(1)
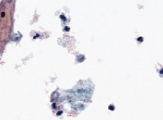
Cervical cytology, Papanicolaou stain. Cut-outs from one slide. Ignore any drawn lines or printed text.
{"finding": "Trichomonas vaginalis", "category": "organism"}
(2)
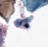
{"finding": "Trichomonas vaginalis", "category": "organism"}
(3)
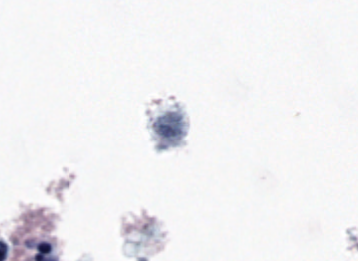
{"finding": "Trichomonas vaginalis", "category": "organism"}